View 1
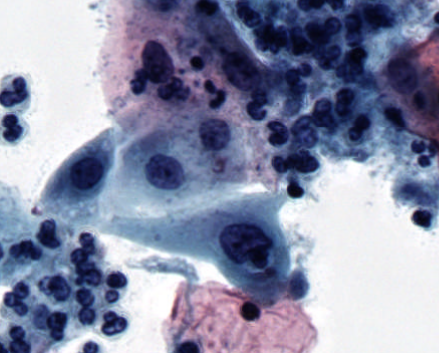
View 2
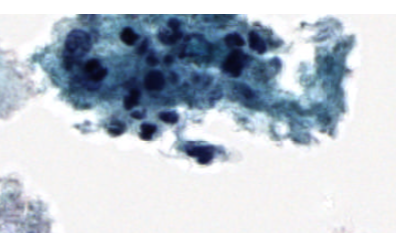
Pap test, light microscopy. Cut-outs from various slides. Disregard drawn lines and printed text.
View 1: squamous metaplasia
View 2: polymorphonuclear neutrophil(s)